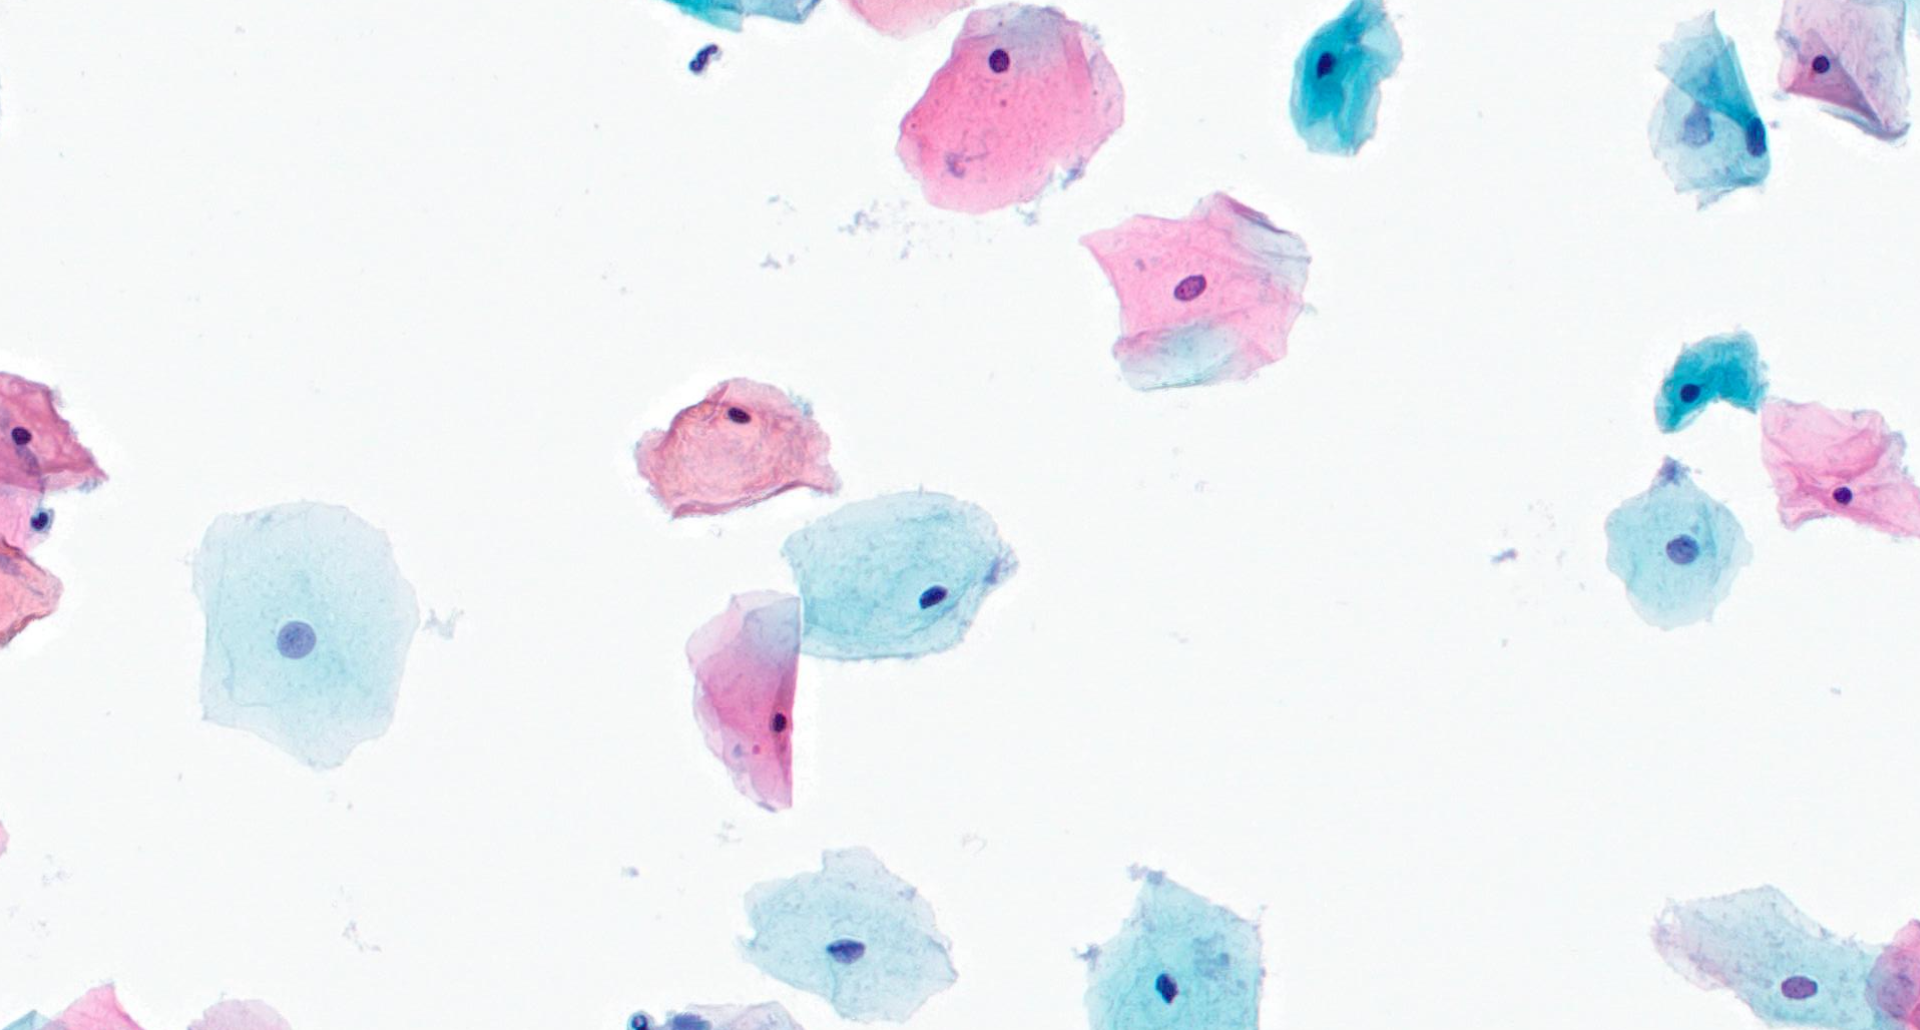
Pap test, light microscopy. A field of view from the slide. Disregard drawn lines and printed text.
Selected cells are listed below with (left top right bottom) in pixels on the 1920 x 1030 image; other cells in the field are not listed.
1. Intermediate squamous cell(s): (144 457 494 816)
2. Intermediate squamous cell(s): (688 807 1042 1030)
3. Superficial squamous cell(s): (1058 175 1358 426)
4. Intermediate squamous cell(s): (1541 462 1784 665)
5. Intermediate squamous cell(s): (1599 0 1816 263)